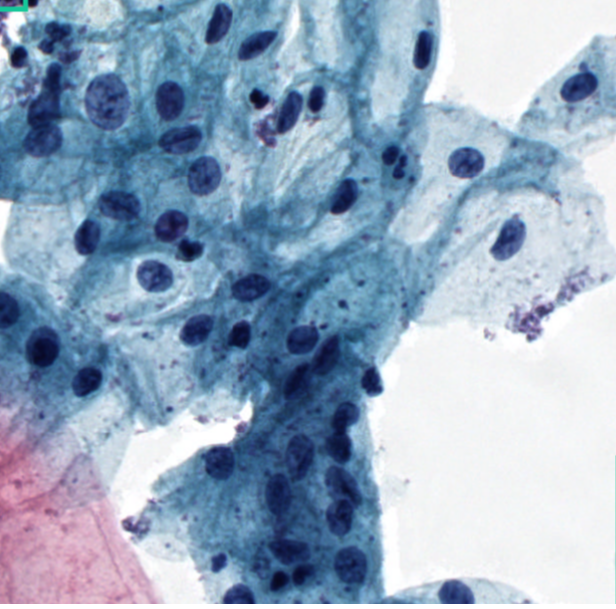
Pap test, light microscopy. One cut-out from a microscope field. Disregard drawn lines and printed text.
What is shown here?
The finding here is intermediate squamous cell(s).